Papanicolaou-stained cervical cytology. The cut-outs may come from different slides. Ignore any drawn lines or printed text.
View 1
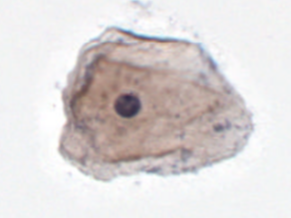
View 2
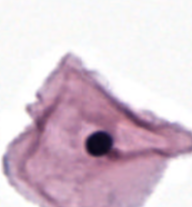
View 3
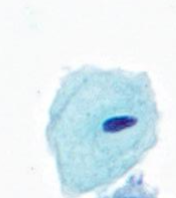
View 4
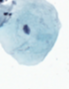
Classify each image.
View 1: superficial squamous cell(s)
View 2: superficial squamous cell(s)
View 3: superficial squamous cell(s)
View 4: superficial squamous cell(s)